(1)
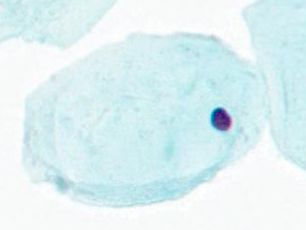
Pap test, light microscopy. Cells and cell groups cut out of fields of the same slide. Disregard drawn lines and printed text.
The finding here is superficial squamous cell(s).
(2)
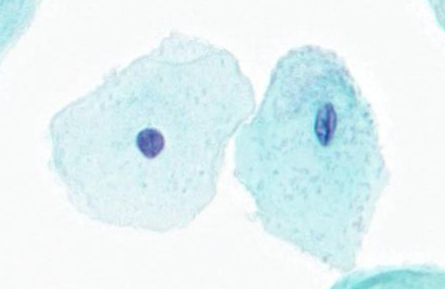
Interpretation: intermediate squamous cell(s).
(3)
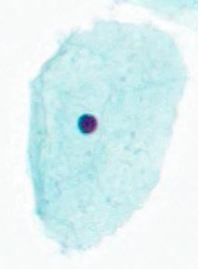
This shows superficial squamous cell(s).
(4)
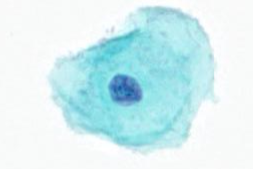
Read as intermediate squamous cell(s).
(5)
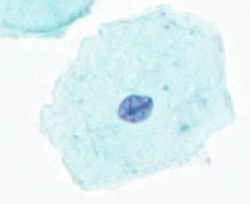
Seen here: intermediate squamous cell(s) (category: normal cellular component).
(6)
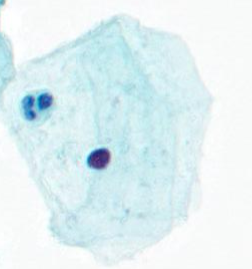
Interpretation: superficial squamous cell(s).
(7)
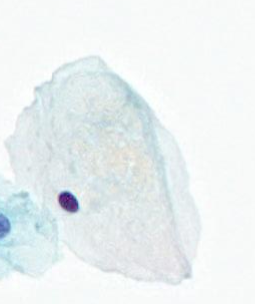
Superficial squamous cell(s). Category: normal cellular component.
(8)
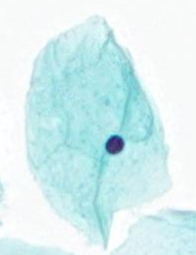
Superficial squamous cell(s). Category: normal cellular component.